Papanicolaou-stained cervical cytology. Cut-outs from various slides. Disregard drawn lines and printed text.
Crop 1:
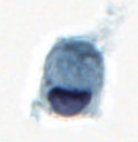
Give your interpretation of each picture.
Endocervical cell(s). Category: normal cellular component.
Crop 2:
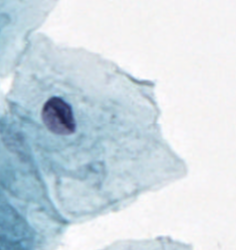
Intermediate squamous cell(s). Category: normal cellular component.
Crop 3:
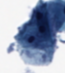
Gardnerella vaginalis.
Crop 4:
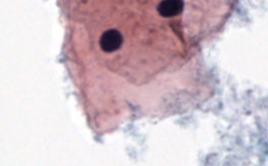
Superficial squamous cell(s).
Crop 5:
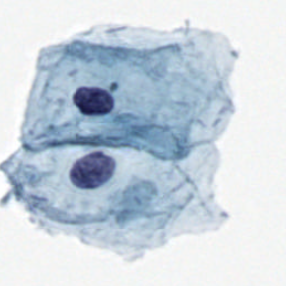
This shows intermediate squamous cell(s).
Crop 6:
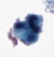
Read as squamous metaplasia.
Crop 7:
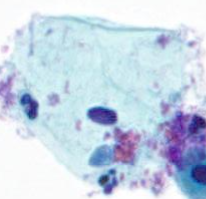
Seen here: superficial squamous cell(s) (category: normal cellular component).
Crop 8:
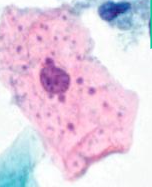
ASC-US.